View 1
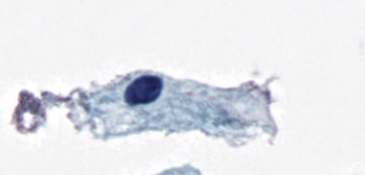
Cervical Pap test under the microscope.
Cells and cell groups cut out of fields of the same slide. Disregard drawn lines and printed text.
Intermediate squamous cell(s).
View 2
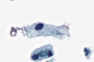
This shows intermediate squamous cell(s).